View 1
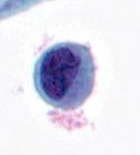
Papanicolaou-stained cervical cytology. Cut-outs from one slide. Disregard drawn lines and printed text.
Finding: high-grade squamous intraepithelial lesion (HSIL)
Category: epithelial cell abnormality, squamous
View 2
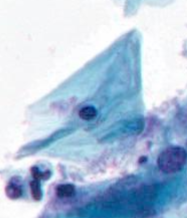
Finding: superficial squamous cell(s)
Category: normal cellular component
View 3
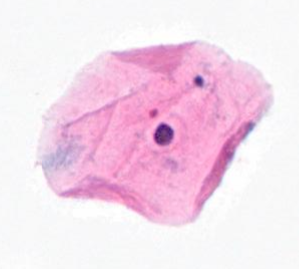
Finding: superficial squamous cell(s)
Category: normal cellular component
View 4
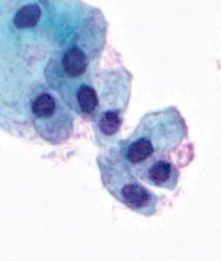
Finding: atypical endocervical cells, not otherwise specified
Category: epithelial cell abnormality, glandular
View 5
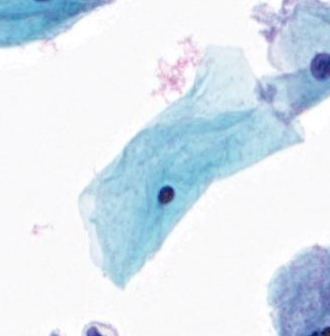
Finding: superficial squamous cell(s)
Category: normal cellular component